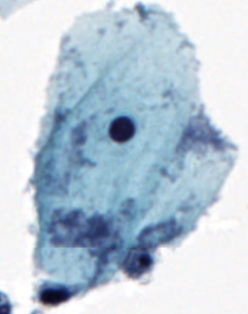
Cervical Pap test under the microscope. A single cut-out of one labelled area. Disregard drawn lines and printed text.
This shows superficial squamous cell(s).